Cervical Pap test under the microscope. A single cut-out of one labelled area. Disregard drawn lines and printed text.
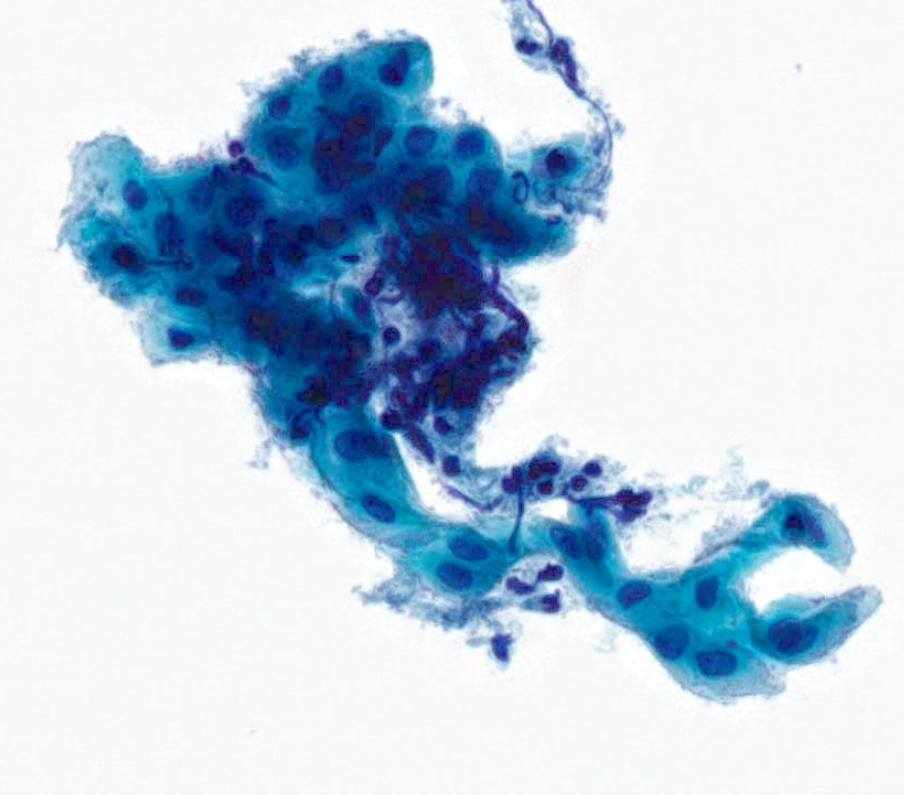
The finding here is parabasal cell(s).